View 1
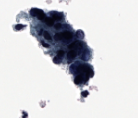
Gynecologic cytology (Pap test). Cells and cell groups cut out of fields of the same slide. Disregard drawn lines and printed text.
HSIL.
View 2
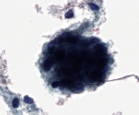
The finding here is HSIL.
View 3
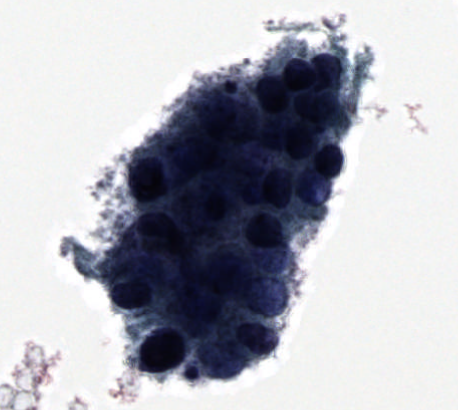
Interpretation: HSIL.
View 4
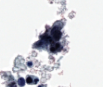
The finding here is HSIL.